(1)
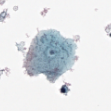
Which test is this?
Pap test, light microscopy.
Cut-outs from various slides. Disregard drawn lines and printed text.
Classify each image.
Intermediate squamous cell(s).
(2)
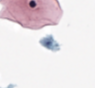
Trichomonas vaginalis.
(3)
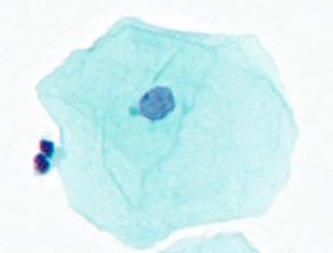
Intermediate squamous cell(s).
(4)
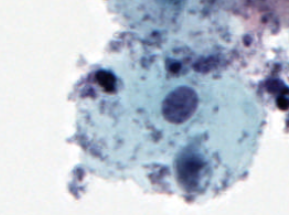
The finding here is shift in flora suggestive of bacterial vaginosis.